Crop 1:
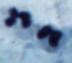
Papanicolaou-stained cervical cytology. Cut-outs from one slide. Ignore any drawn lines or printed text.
{"finding": "neutrophil(s)"}
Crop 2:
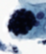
{"finding": "endocervical cell(s)", "category": "normal cellular component"}
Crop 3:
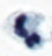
{"finding": "neutrophil(s)"}